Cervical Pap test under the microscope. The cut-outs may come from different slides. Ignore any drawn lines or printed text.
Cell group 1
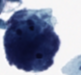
Finding: shift in flora suggestive of bacterial vaginosis
Category: organism
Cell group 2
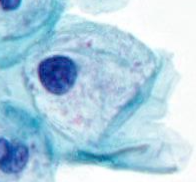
Finding: atypical squamous cells of undetermined significance (ASC-US)
Category: epithelial cell abnormality, squamous
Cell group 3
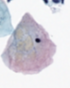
Finding: superficial squamous cell(s)
Category: normal cellular component
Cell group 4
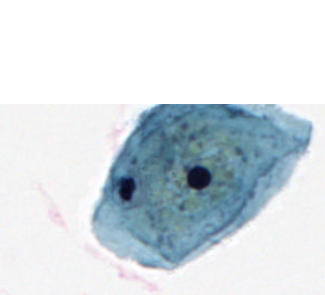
Finding: pregnancy-associated change
Category: non-neoplastic finding
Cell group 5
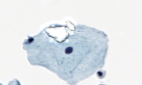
Finding: superficial squamous cell(s)
Category: normal cellular component
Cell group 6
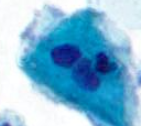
Finding: squamous metaplasia
Category: non-neoplastic finding
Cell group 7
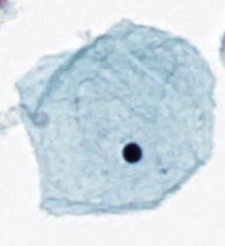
Finding: superficial squamous cell(s)
Category: normal cellular component
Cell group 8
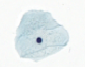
Finding: superficial squamous cell(s)
Category: normal cellular component